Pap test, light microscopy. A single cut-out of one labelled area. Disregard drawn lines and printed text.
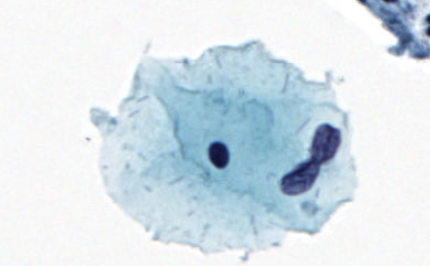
Intermediate squamous cell(s). Category: normal cellular component.